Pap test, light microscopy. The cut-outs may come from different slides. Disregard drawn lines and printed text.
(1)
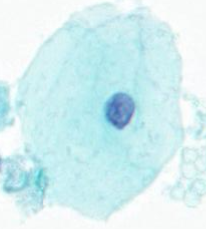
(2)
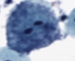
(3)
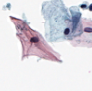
Image 1: intermediate squamous cell(s)
Image 2: Gardnerella vaginalis
Image 3: keratotic change